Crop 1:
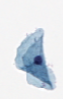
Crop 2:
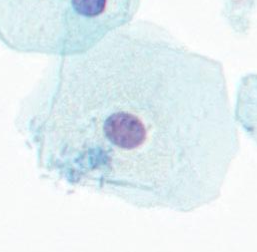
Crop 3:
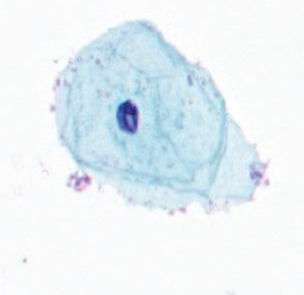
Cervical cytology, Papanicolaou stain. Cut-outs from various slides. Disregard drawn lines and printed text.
{"crop_1": "intermediate squamous cell(s)", "crop_2": "intermediate squamous cell(s)", "crop_3": "intermediate squamous cell(s)"}